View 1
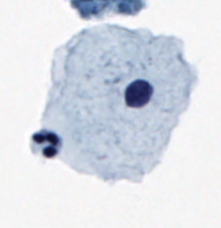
Gynecologic cytology (Pap test).
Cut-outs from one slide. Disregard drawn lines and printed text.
Read as intermediate squamous cell(s).
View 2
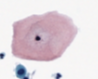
Seen here: superficial squamous cell(s) (category: normal cellular component).
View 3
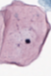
Read as superficial squamous cell(s).
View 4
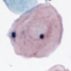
Superficial squamous cell(s). Category: normal cellular component.
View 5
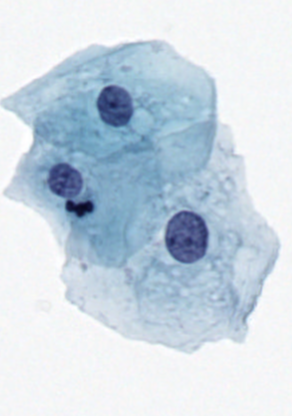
The finding here is intermediate squamous cell(s).